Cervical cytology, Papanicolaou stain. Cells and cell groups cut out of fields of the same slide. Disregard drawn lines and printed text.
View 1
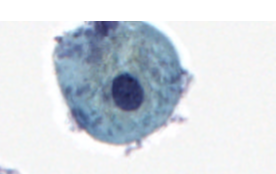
Interpretation: parabasal cell(s).
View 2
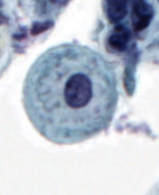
Parabasal cell(s).
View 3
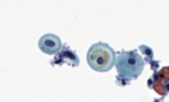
Interpretation: parabasal cell(s).
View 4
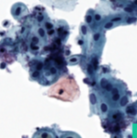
Atypical squamous cells, cannot exclude HSIL (ASC-H). Category: epithelial cell abnormality, squamous.
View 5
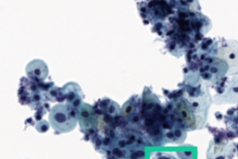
Atypical squamous cells, cannot exclude HSIL (ASC-H). Category: epithelial cell abnormality, squamous.
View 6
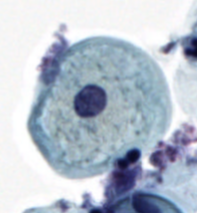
Seen here: parabasal cell(s) (category: normal cellular component).